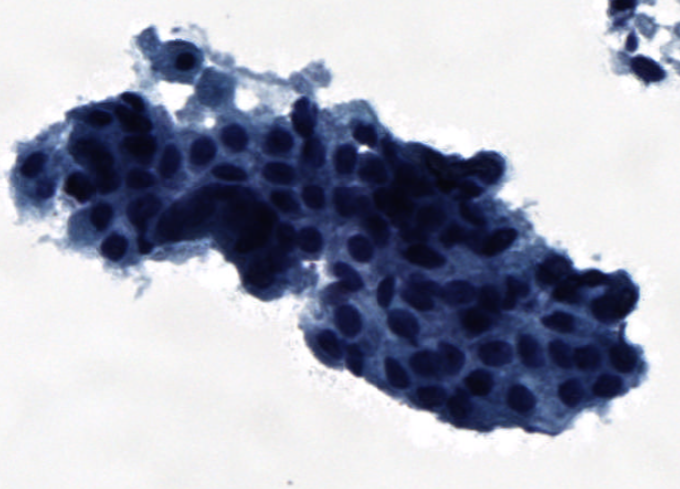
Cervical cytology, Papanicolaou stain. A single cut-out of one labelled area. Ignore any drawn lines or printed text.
{"finding": "parabasal cell(s)", "category": "normal cellular component"}